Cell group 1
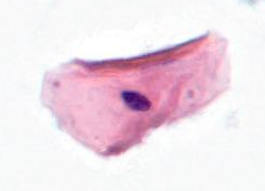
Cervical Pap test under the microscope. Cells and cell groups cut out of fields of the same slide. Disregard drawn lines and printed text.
The finding here is superficial squamous cell(s).
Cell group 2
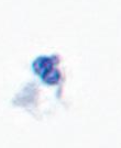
The finding here is neutrophil(s).
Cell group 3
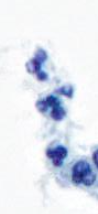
Neutrophil(s).
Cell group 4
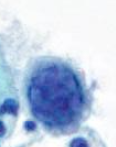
HSV-infected cell(s). Category: organism.